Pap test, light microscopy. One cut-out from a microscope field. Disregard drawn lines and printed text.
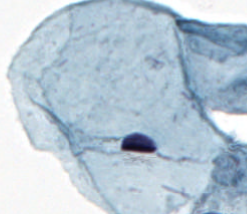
Finding: superficial squamous cell(s)
Category: normal cellular component